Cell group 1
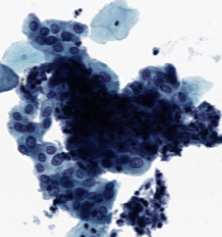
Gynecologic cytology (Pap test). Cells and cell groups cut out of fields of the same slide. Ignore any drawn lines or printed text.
Finding: squamous cell(s) with repair
Category: non-neoplastic finding
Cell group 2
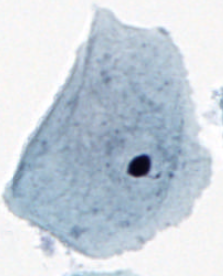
Finding: intermediate squamous cell(s)
Category: normal cellular component
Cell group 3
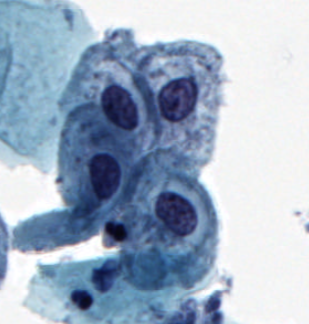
Finding: parabasal cell(s)
Category: normal cellular component
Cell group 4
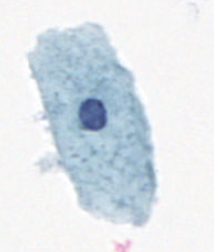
Finding: intermediate squamous cell(s)
Category: normal cellular component
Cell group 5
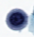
Finding: atypical squamous cells, cannot exclude HSIL (ASC-H)
Category: epithelial cell abnormality, squamous
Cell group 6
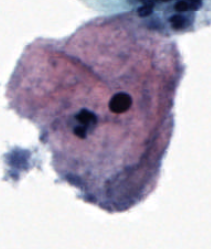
Finding: Gardnerella vaginalis (shift in flora suggestive of bacterial vaginosis)
Category: organism